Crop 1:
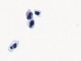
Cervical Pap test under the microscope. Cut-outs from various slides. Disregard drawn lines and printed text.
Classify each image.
The finding here is polymorphonuclear neutrophil(s).
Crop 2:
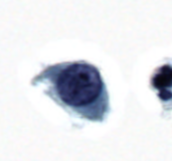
Read as HSIL.
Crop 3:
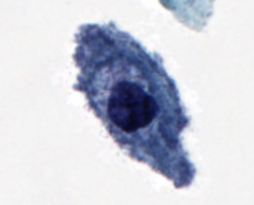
This shows LSIL.
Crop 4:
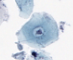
Squamous cell(s) with a perinuclear halo.
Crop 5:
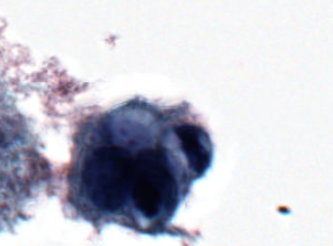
Endocervical adenocarcinoma.
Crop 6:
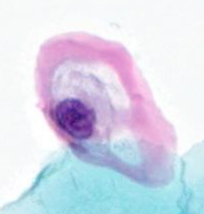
LSIL. Category: epithelial cell abnormality, squamous.